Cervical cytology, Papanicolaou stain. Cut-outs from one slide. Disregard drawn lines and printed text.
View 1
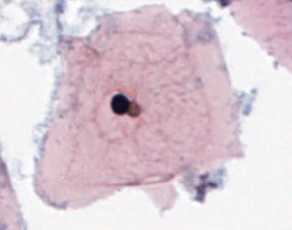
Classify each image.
The finding here is superficial squamous cell(s).
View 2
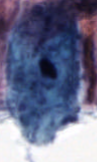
Interpretation: intermediate squamous cell(s).
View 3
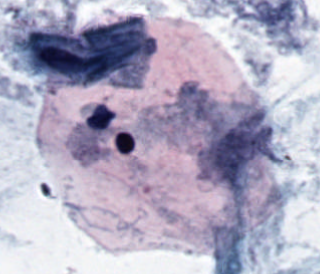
Superficial squamous cell(s).